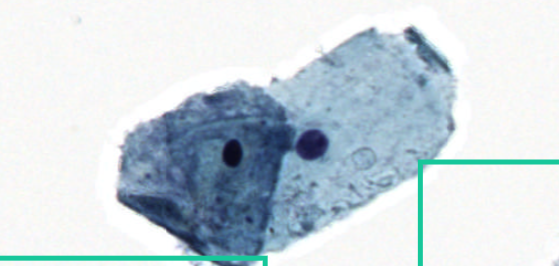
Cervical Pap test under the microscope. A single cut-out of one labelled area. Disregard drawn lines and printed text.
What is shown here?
Intermediate squamous cell(s).